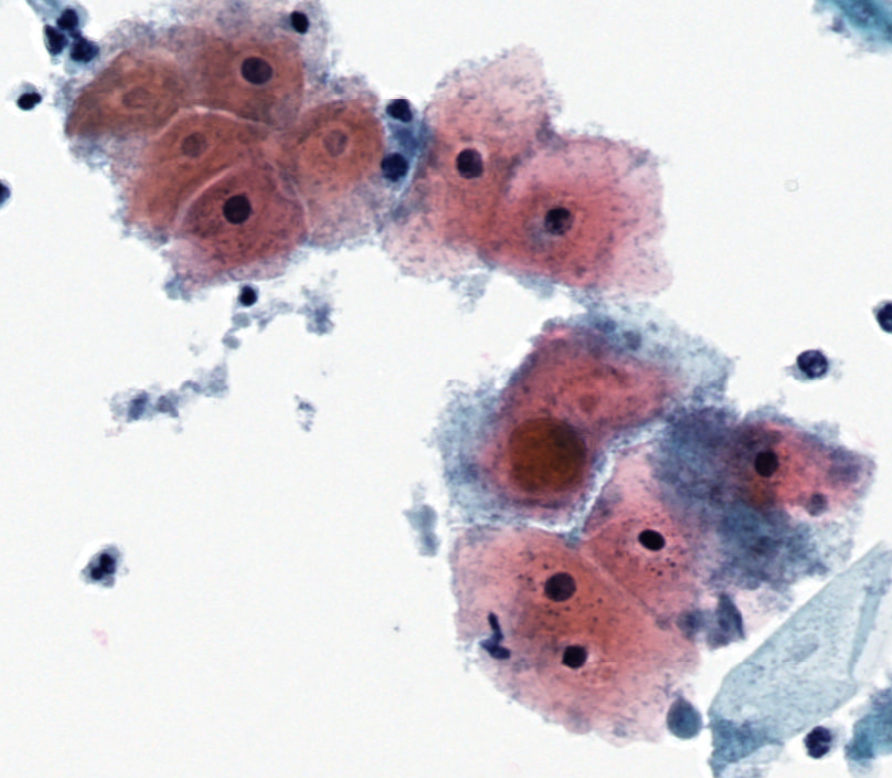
Cervical Pap test under the microscope.
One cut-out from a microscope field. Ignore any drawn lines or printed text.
Gardnerella vaginalis (shift in flora suggestive of bacterial vaginosis).